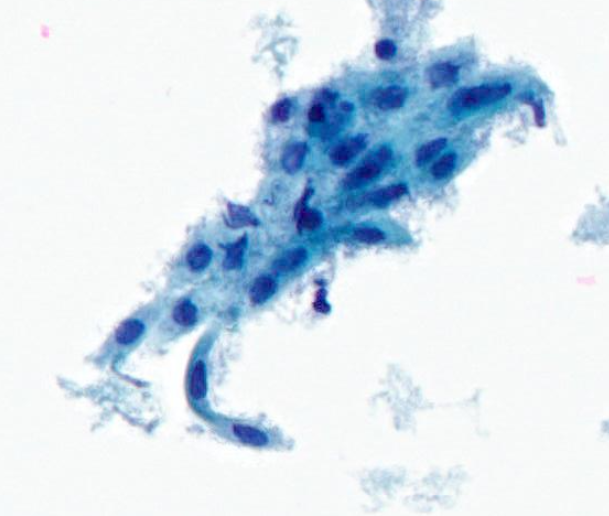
Pap test, light microscopy.
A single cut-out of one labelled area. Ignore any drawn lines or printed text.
Parabasal cell(s). Category: normal cellular component.